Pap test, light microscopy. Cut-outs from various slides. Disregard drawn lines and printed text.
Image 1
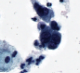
The finding here is adenocarcinoma in situ.
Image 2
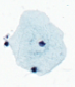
Superficial squamous cell(s). Category: normal cellular component.
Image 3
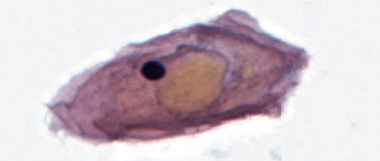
The finding here is superficial squamous cell(s).
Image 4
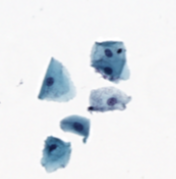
This shows intermediate squamous cell(s).
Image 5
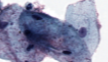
This shows intermediate squamous cell(s).